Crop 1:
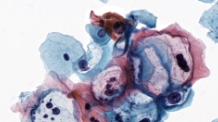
Pap test, light microscopy.
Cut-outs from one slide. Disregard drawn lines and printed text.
Low-grade squamous intraepithelial lesion (LSIL). Category: epithelial cell abnormality, squamous.
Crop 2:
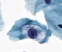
Interpretation: low-grade squamous intraepithelial lesion (LSIL).
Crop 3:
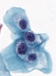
The finding here is low-grade squamous intraepithelial lesion (LSIL).
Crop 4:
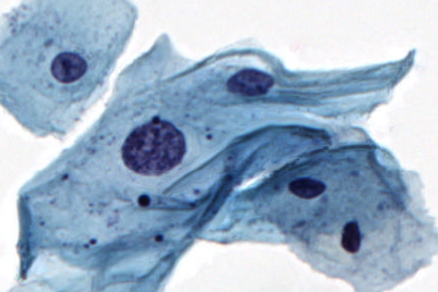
Seen here: ASC-US (category: epithelial cell abnormality, squamous).
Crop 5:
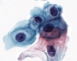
Low-grade squamous intraepithelial lesion (LSIL). Category: epithelial cell abnormality, squamous.